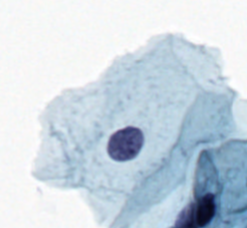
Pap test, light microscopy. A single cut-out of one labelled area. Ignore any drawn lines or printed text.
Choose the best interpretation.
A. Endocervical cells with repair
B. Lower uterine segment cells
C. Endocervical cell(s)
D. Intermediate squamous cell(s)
D. Intermediate squamous cell(s)